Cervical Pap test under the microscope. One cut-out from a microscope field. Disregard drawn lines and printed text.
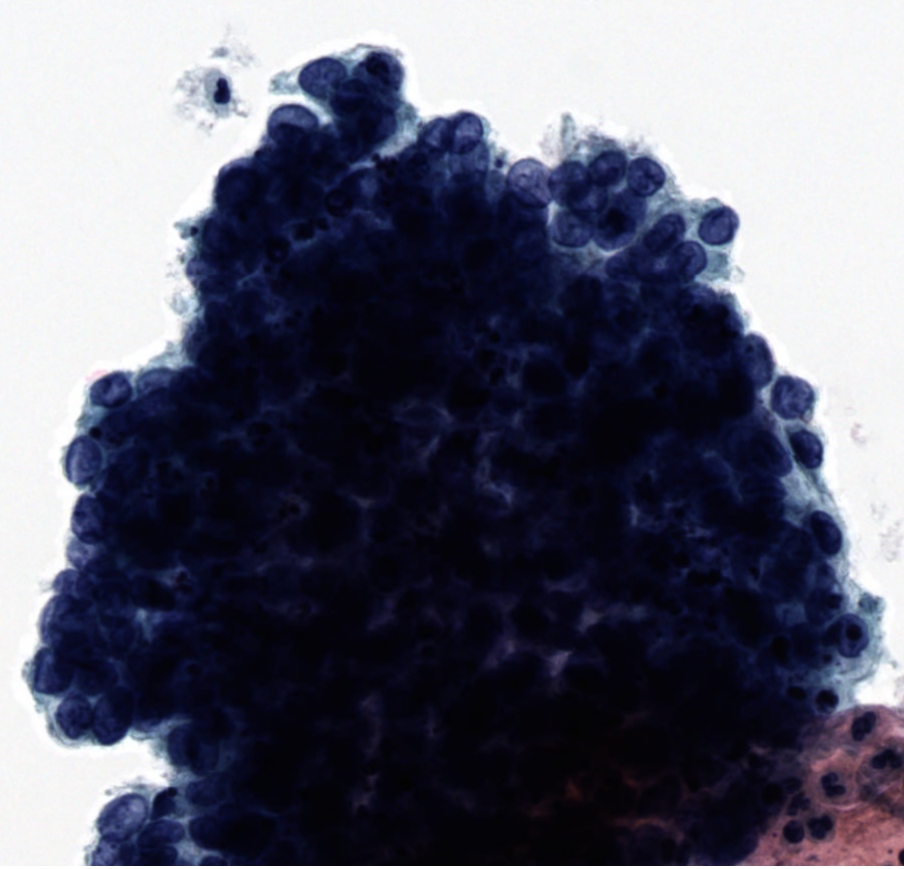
Finding: endometrial cells